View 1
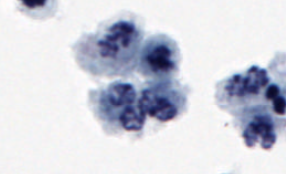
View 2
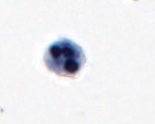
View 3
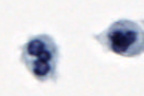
Cervical cytology, Papanicolaou stain.
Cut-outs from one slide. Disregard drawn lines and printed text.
View 1: neutrophil(s)
View 2: neutrophil(s)
View 3: neutrophil(s)